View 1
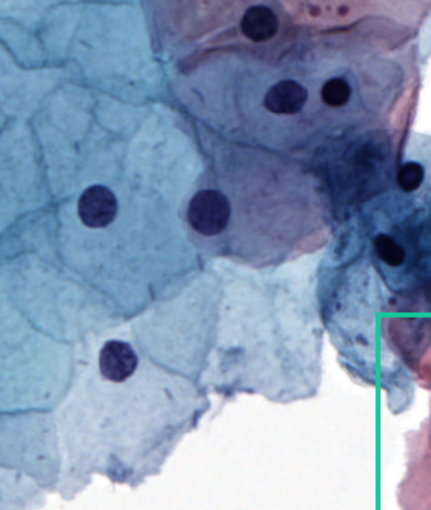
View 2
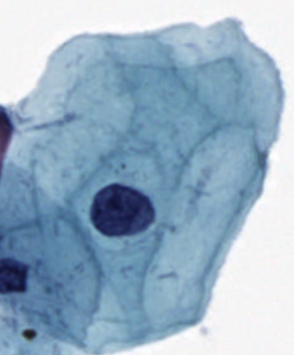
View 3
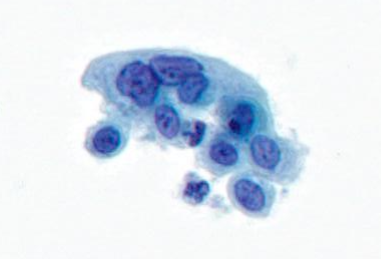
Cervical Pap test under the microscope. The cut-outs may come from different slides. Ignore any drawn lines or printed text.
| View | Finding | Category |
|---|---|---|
| 1 | intermediate squamous cell(s) | normal cellular component |
| 2 | intermediate squamous cell(s) | normal cellular component |
| 3 | high-grade squamous intraepithelial lesion (HSIL) | epithelial cell abnormality, squamous |